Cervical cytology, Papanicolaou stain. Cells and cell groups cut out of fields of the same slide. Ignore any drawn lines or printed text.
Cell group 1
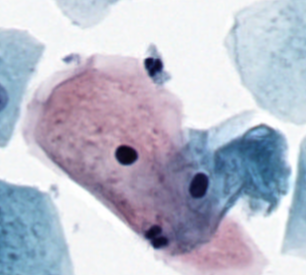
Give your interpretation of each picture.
Seen here: superficial squamous cell(s) (category: normal cellular component).
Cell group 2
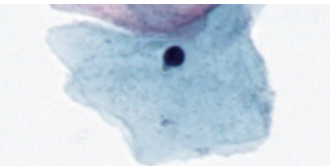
Interpretation: superficial squamous cell(s).
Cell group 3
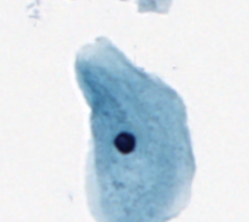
Read as superficial squamous cell(s).
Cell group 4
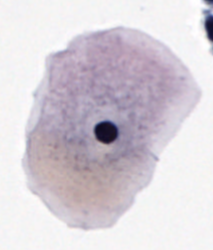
Interpretation: superficial squamous cell(s).